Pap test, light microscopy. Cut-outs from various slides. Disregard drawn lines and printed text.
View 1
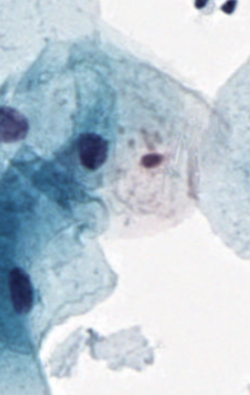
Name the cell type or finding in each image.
The finding here is intermediate squamous cell(s).
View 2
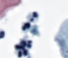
This shows Trichomonas vaginalis.
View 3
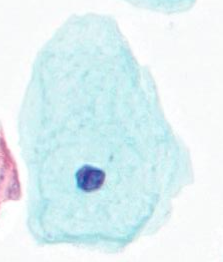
Intermediate squamous cell(s).
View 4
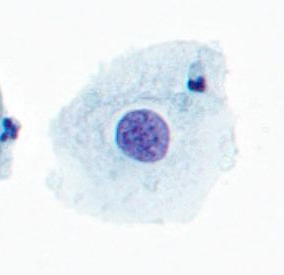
Read as LSIL.
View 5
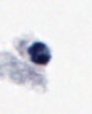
Read as neutrophil(s).
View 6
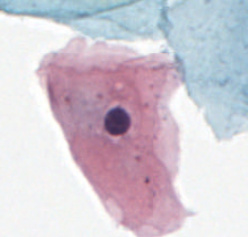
This shows superficial squamous cell(s).